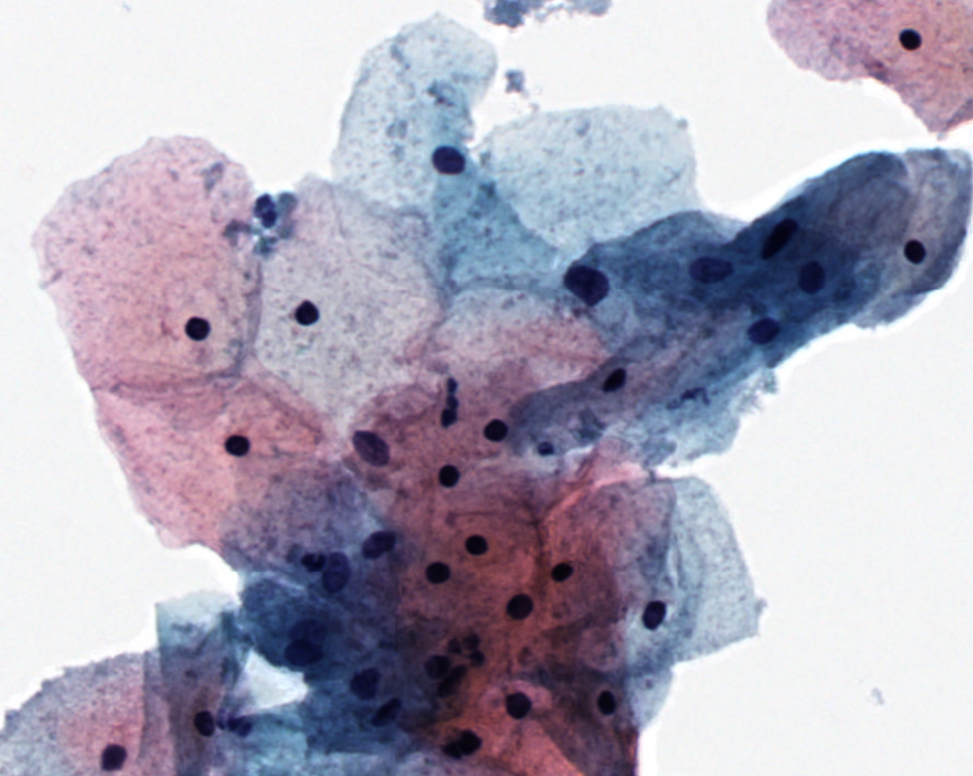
Cervical Pap test under the microscope.
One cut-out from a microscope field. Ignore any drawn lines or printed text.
Read as Gardnerella vaginalis (shift in flora suggestive of bacterial vaginosis).